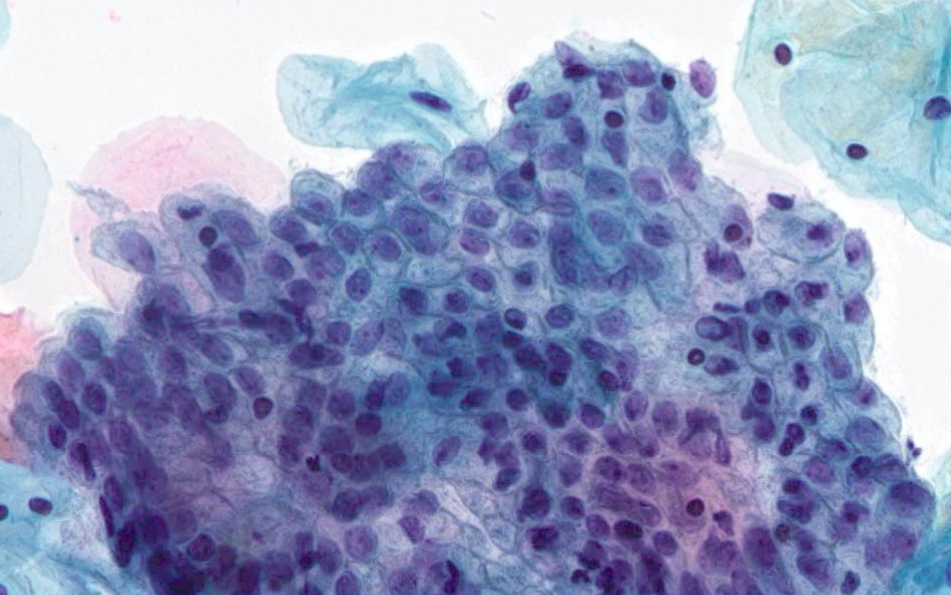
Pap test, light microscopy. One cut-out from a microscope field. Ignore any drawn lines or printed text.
Finding: endocervical glandular cell(s)
Category: normal cellular component